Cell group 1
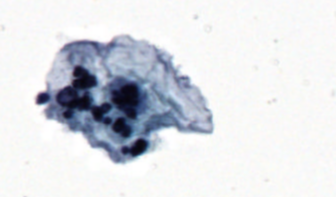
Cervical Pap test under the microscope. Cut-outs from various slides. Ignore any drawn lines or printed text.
Interpretation: intermediate squamous cell(s).
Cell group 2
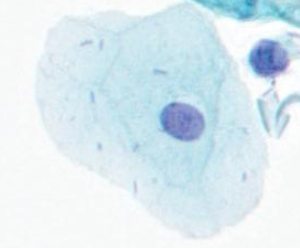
Seen here: intermediate squamous cell(s) (category: normal cellular component).
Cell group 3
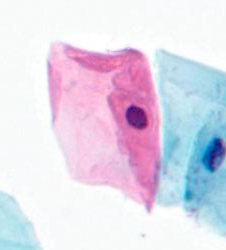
Interpretation: superficial squamous cell(s).
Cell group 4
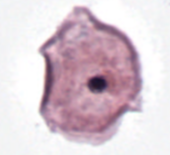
Superficial squamous cell(s).